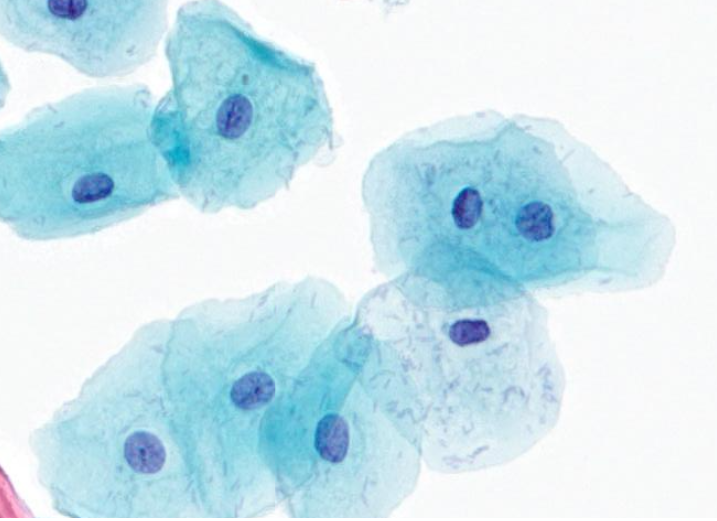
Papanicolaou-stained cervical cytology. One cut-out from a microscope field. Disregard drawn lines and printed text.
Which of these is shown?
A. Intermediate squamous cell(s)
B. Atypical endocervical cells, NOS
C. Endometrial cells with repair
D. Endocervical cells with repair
A. Intermediate squamous cell(s)